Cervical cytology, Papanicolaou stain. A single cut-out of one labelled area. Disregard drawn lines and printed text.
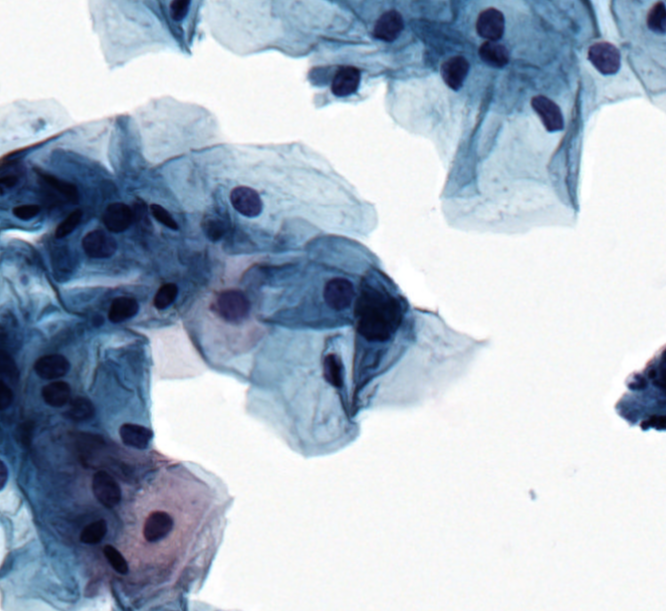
{"finding": "ASC-US", "category": "epithelial cell abnormality, squamous"}